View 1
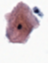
Gynecologic cytology (Pap test).
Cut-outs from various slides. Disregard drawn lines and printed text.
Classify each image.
Read as superficial squamous cell(s).
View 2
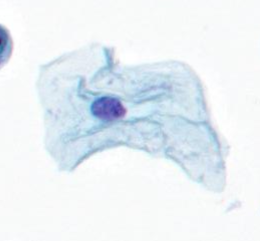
The finding here is superficial squamous cell(s).
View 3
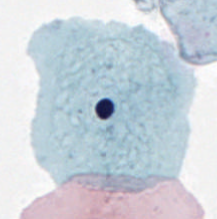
Interpretation: superficial squamous cell(s).
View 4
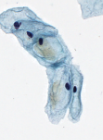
The finding here is superficial squamous cell(s).